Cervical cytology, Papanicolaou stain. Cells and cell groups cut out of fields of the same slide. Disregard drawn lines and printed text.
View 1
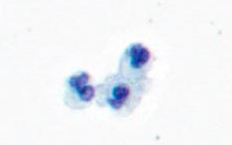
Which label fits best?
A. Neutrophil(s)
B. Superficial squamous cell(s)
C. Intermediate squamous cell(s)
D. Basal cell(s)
A. Neutrophil(s)
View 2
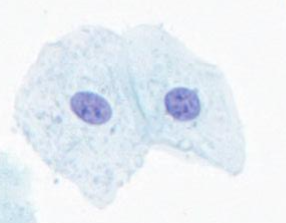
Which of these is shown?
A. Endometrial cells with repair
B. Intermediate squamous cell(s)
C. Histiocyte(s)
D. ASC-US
B. Intermediate squamous cell(s)
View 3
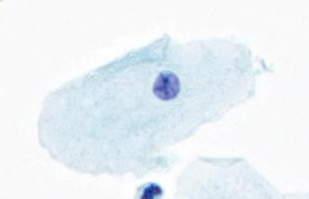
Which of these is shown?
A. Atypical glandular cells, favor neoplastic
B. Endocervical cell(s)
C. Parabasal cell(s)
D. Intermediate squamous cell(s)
D. Intermediate squamous cell(s)